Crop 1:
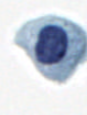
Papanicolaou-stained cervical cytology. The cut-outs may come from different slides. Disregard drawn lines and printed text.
Interpretation: squamous metaplasia.
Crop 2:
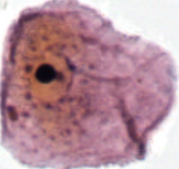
Interpretation: superficial squamous cell(s).
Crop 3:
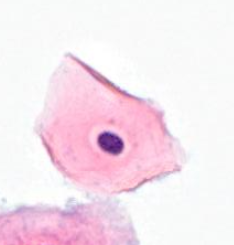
Seen here: superficial squamous cell(s) (category: normal cellular component).
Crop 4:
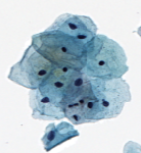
Intermediate squamous cell(s).
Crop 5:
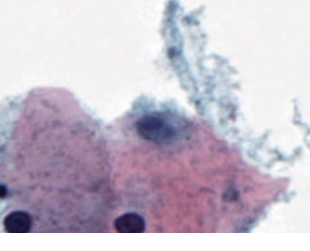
Seen here: Trichomonas vaginalis (category: organism).